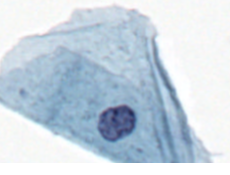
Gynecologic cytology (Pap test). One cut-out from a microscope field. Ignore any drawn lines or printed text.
Finding: intermediate squamous cell(s)
Category: normal cellular component